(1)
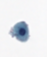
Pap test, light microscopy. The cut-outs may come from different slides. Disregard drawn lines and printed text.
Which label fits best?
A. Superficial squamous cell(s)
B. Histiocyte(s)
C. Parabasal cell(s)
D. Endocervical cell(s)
C. Parabasal cell(s)
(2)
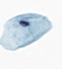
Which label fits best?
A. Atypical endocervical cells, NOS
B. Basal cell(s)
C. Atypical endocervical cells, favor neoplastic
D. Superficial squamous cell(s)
D. Superficial squamous cell(s)
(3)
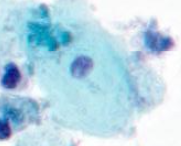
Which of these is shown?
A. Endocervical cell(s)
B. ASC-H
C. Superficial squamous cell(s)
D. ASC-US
C. Superficial squamous cell(s)